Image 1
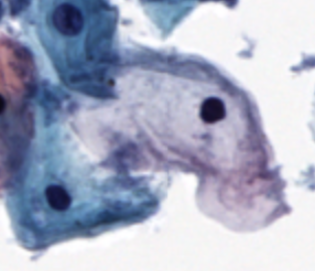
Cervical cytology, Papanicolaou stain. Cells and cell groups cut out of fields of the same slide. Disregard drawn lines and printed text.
Superficial squamous cell(s).
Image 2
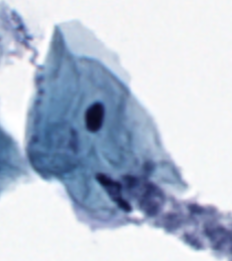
Seen here: superficial squamous cell(s) (category: normal cellular component).
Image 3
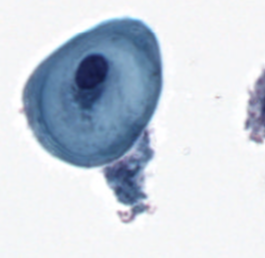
Squamous metaplasia.
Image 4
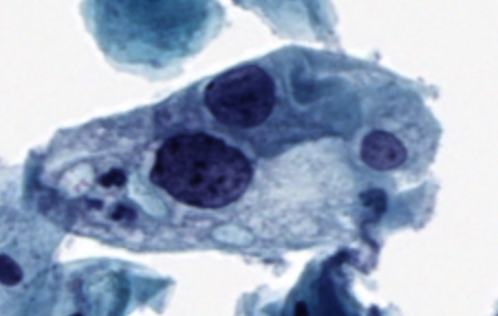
Low-grade squamous intraepithelial lesion (LSIL). Category: epithelial cell abnormality, squamous.
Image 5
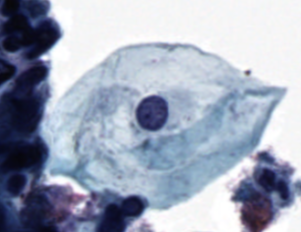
Intermediate squamous cell(s). Category: normal cellular component.